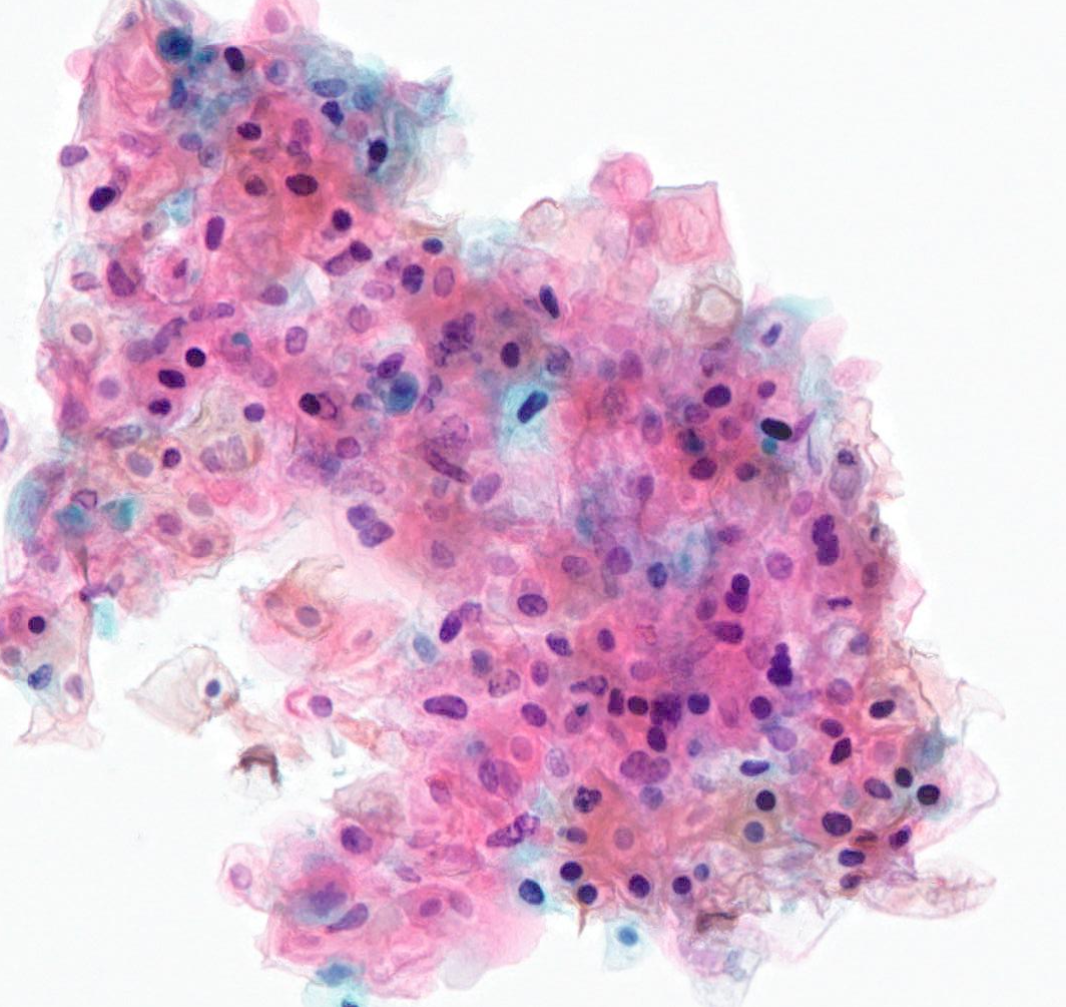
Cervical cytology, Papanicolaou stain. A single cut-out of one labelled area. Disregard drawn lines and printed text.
Low-grade squamous intraepithelial lesion (LSIL). Category: epithelial cell abnormality, squamous.